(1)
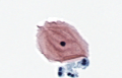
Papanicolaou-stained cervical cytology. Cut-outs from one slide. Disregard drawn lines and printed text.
{"finding": "superficial squamous cell(s)", "category": "normal cellular component"}
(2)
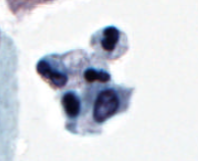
{"finding": "neutrophil(s)"}
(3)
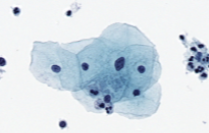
{"finding": "intermediate squamous cell(s)", "category": "normal cellular component"}
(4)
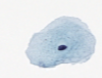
{"finding": "superficial squamous cell(s)", "category": "normal cellular component"}
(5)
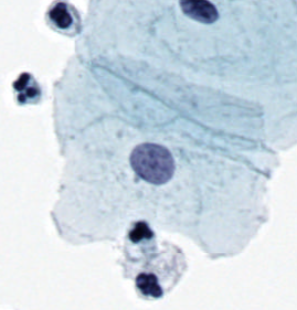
{"finding": "intermediate squamous cell(s)", "category": "normal cellular component"}
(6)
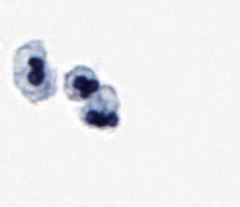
{"finding": "neutrophil(s)"}
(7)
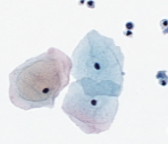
{"finding": "superficial squamous cell(s)", "category": "normal cellular component"}
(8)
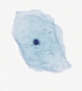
{"finding": "superficial squamous cell(s)", "category": "normal cellular component"}